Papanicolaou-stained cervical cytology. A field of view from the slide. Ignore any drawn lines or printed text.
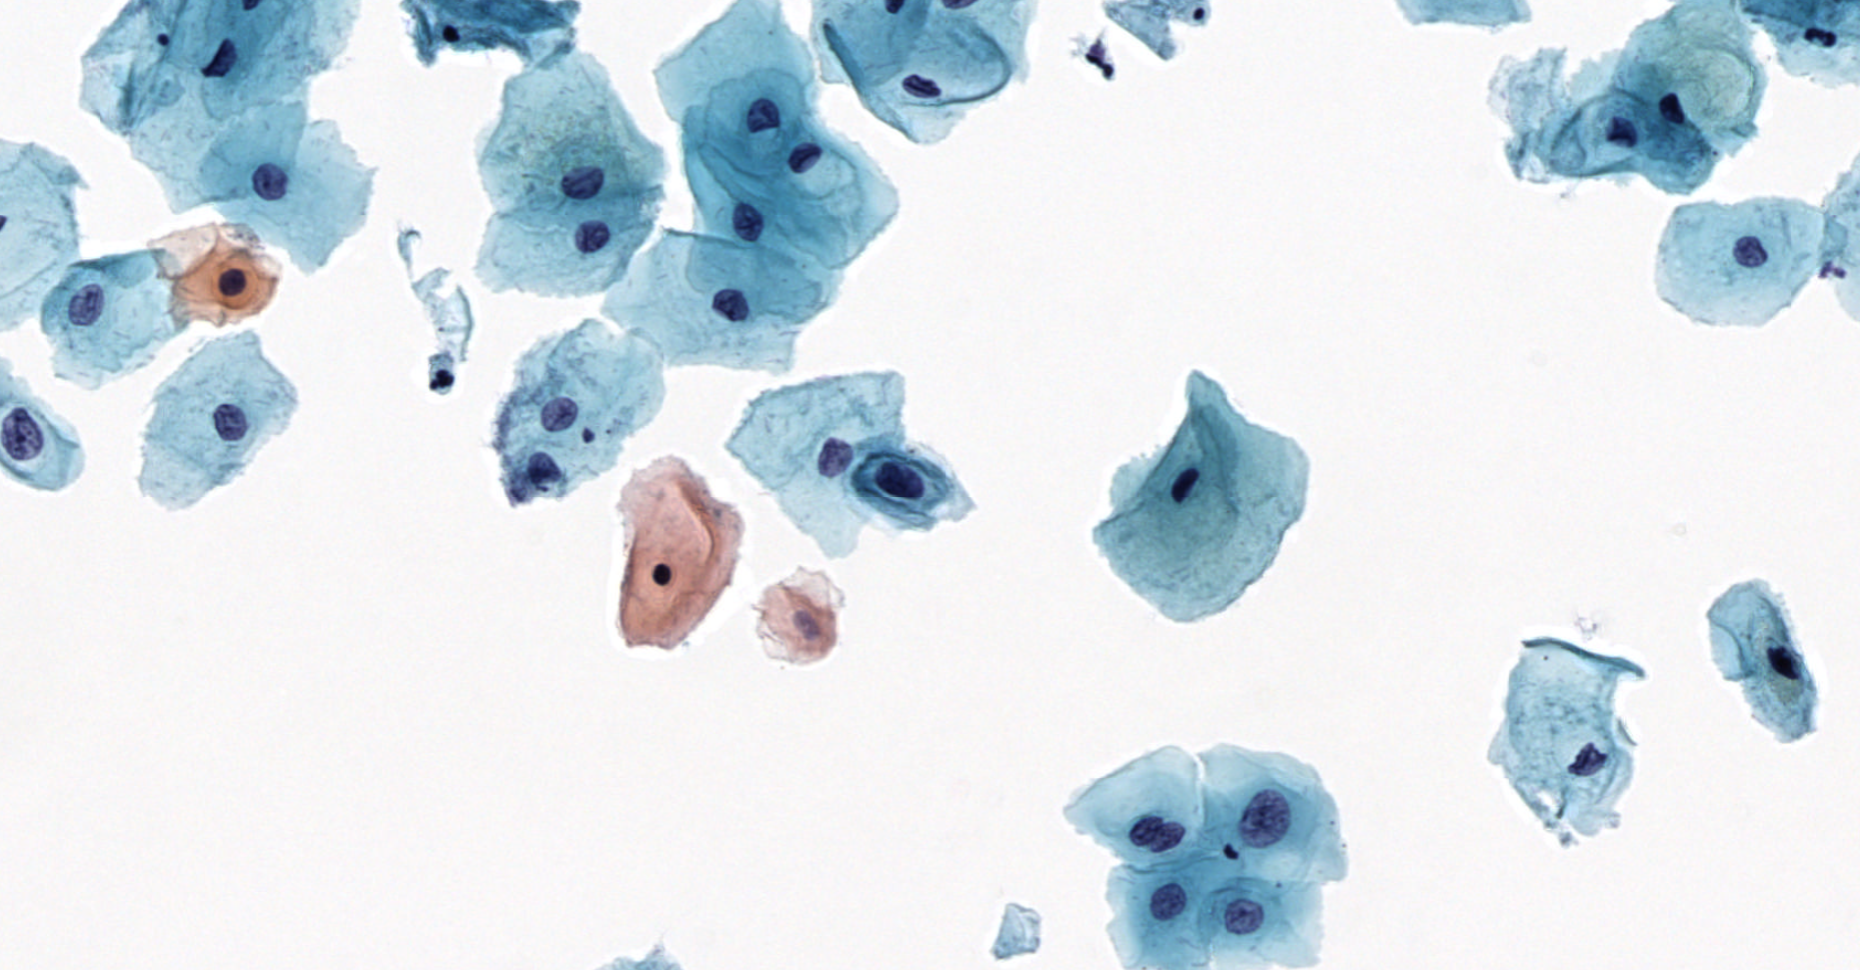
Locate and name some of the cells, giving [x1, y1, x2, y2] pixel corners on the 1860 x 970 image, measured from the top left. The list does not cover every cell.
- [39, 0, 421, 262]: intermediate squamous cell(s)
- [116, 329, 395, 517]: intermediate squamous cell(s)
- [474, 55, 671, 301]: intermediate squamous cell(s)
- [485, 320, 701, 532]: intermediate squamous cell(s)
- [848, 416, 1002, 530]: ASC-US
- [1168, 738, 1381, 908]: ASC-US
- [1427, 589, 1689, 873]: intermediate squamous cell(s)
- [1619, 169, 1860, 359]: intermediate squamous cell(s)